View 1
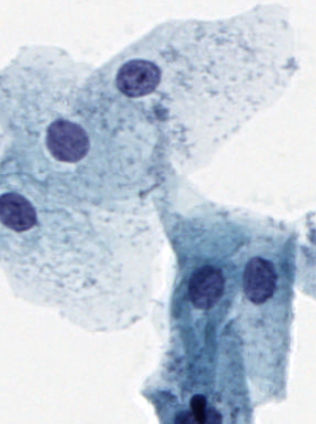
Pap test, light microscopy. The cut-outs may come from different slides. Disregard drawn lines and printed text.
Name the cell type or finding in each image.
Read as intermediate squamous cell(s).
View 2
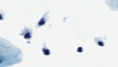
Interpretation: polymorphonuclear neutrophil(s).
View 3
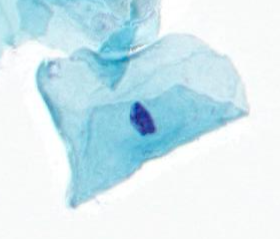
Intermediate squamous cell(s).
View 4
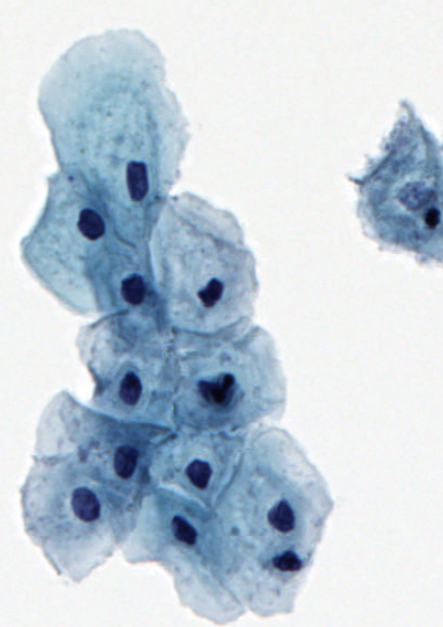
Read as intermediate squamous cell(s).